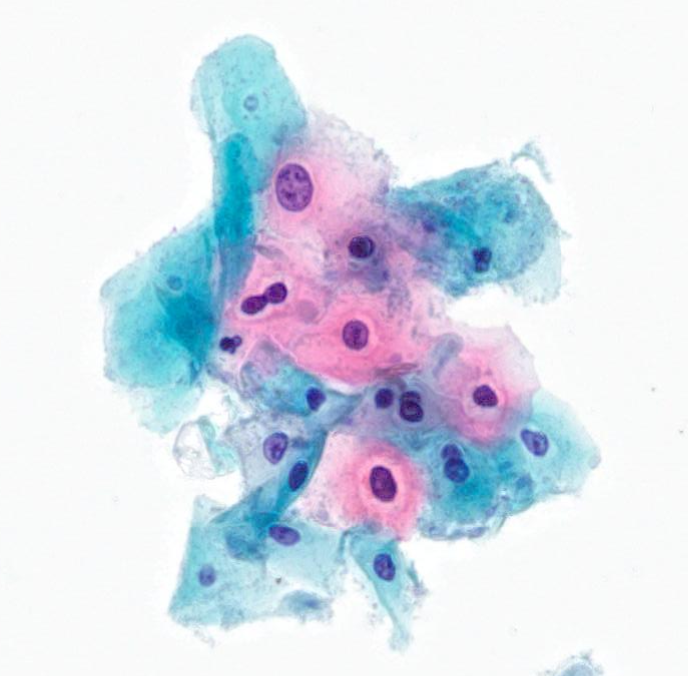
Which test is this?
Pap test, light microscopy.
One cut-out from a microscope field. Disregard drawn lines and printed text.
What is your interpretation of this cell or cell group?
Seen here: Trichomonas vaginalis (category: organism).